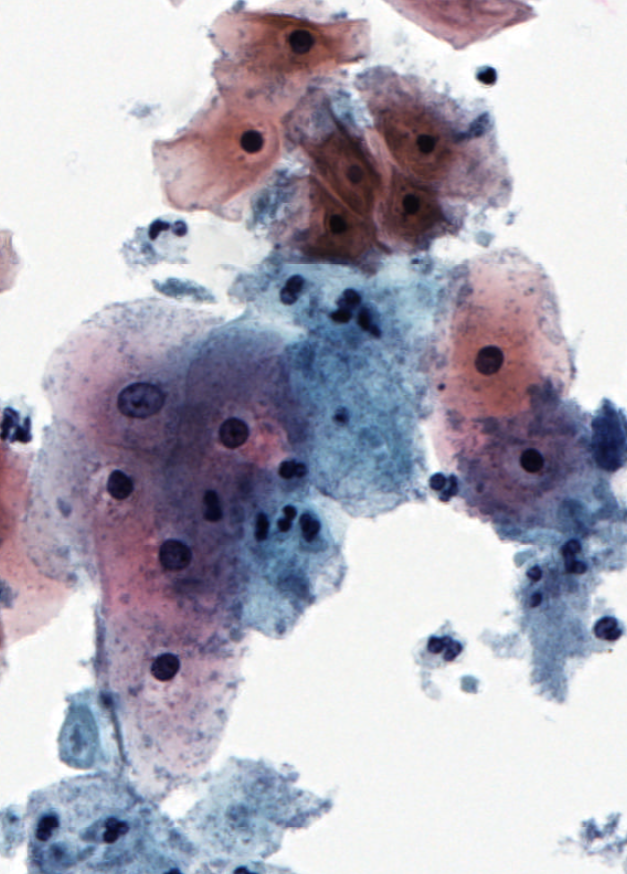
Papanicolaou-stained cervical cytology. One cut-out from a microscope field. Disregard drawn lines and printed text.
{"finding": "Gardnerella vaginalis", "category": "organism"}